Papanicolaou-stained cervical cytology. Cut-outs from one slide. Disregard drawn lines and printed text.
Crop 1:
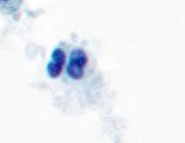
Polymorphonuclear neutrophil(s).
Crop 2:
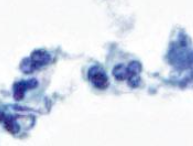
The finding here is polymorphonuclear neutrophil(s).
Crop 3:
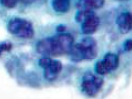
This shows polymorphonuclear neutrophil(s).
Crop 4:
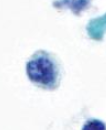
Interpretation: polymorphonuclear neutrophil(s).
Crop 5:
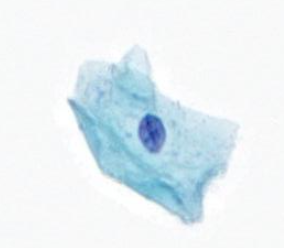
Intermediate squamous cell(s). Category: normal cellular component.
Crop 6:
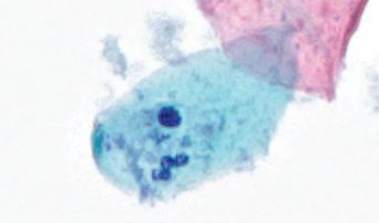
Superficial squamous cell(s). Category: normal cellular component.
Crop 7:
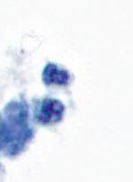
This shows polymorphonuclear neutrophil(s).
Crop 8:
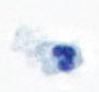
This shows polymorphonuclear neutrophil(s).